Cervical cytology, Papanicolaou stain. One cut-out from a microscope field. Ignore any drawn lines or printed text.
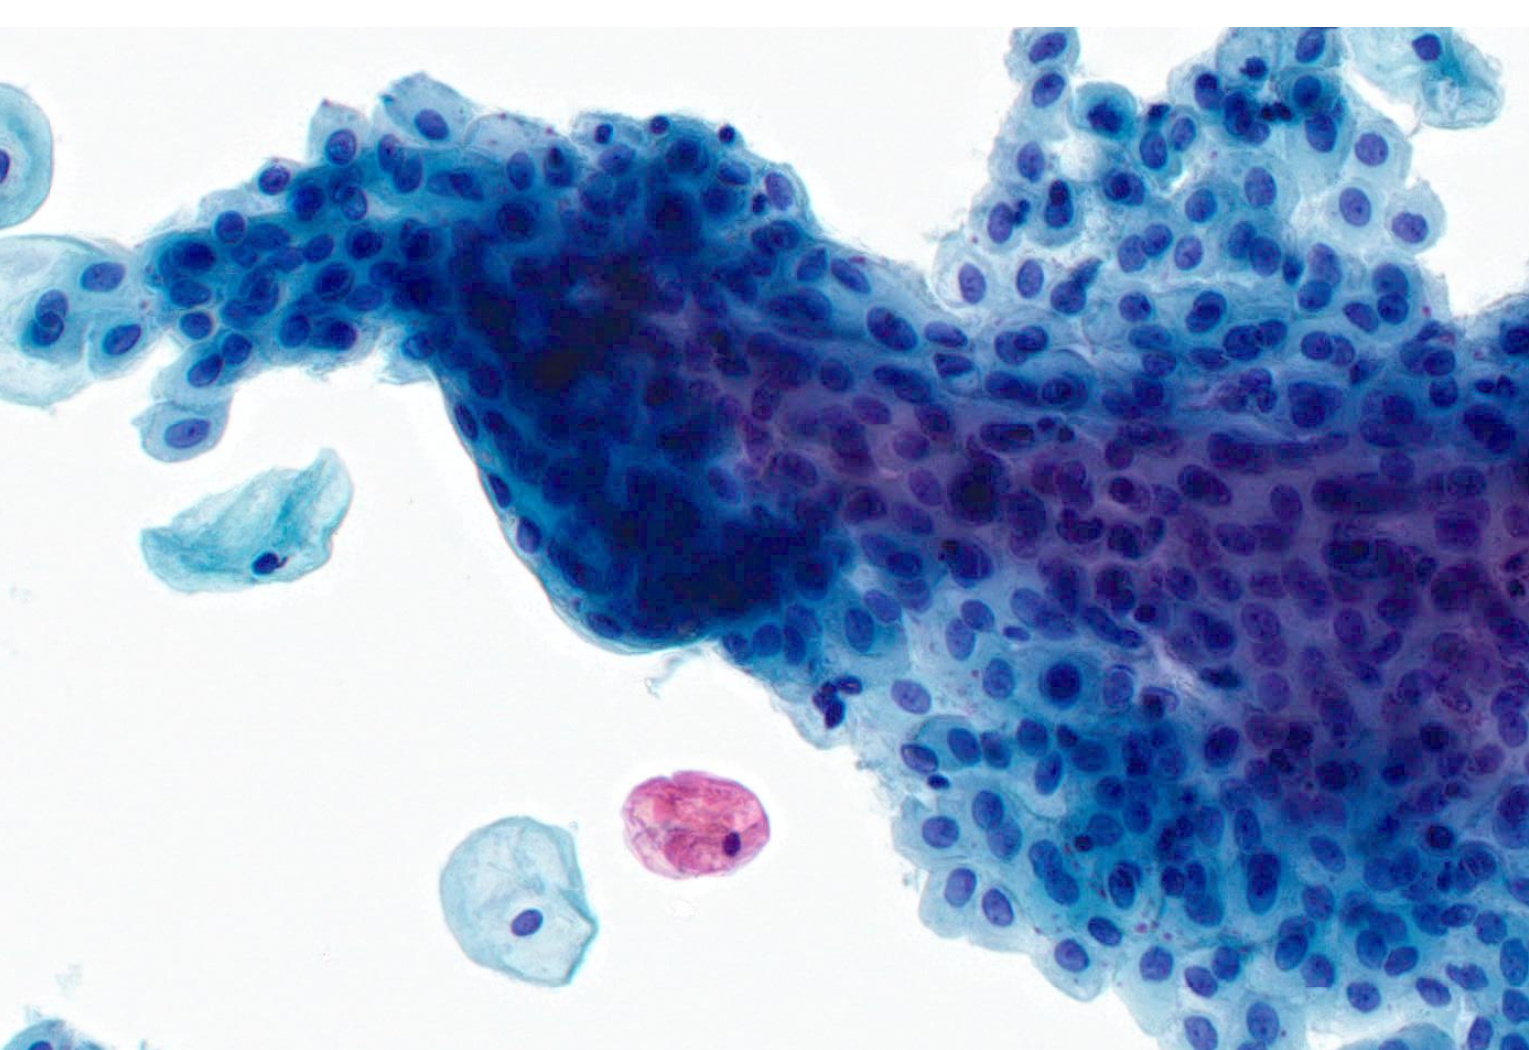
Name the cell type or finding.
The finding here is squamous metaplasia.